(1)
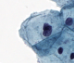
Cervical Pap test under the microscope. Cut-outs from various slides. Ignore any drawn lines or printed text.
Finding: ASC-US
Category: epithelial cell abnormality, squamous
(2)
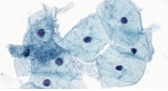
Finding: Gardnerella vaginalis
Category: organism